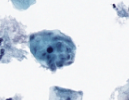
Pap test, light microscopy.
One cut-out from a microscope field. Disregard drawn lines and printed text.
Trichomonas vaginalis.